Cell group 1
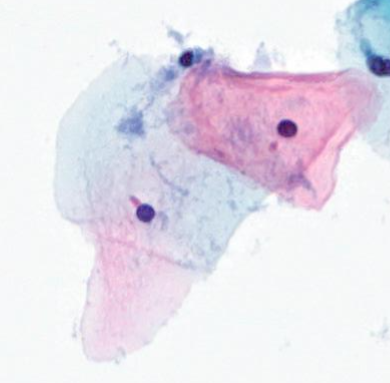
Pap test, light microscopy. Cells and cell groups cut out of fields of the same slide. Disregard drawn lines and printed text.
Finding: superficial squamous cell(s)
Category: normal cellular component
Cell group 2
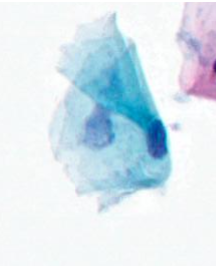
Finding: intermediate squamous cell(s)
Category: normal cellular component
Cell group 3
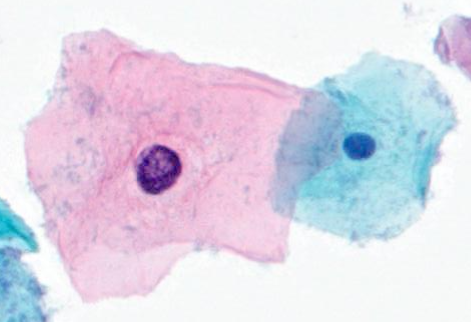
Finding: atypical squamous cells of undetermined significance (ASC-US)
Category: epithelial cell abnormality, squamous